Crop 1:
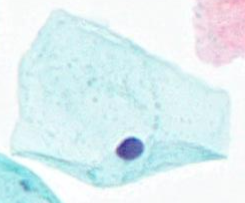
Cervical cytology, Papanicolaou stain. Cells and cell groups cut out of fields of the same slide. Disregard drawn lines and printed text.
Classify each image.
Intermediate squamous cell(s). Category: normal cellular component.
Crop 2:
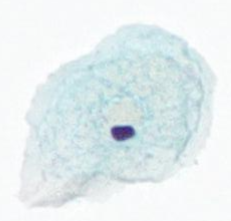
Seen here: superficial squamous cell(s) (category: normal cellular component).
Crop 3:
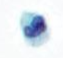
Read as polymorphonuclear neutrophil(s).